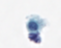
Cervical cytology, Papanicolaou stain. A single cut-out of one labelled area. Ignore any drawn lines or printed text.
{"finding": "squamous metaplasia", "category": "non-neoplastic finding"}